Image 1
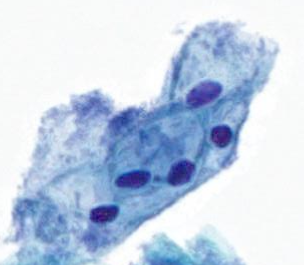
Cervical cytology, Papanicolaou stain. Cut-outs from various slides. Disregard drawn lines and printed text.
Read as shift in flora suggestive of bacterial vaginosis.
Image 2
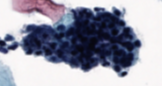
Atypical endocervical cells, not otherwise specified.
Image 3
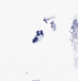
Neutrophil(s).
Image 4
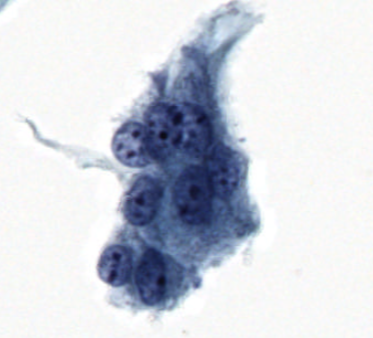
This shows atypical glandular cells, favor neoplastic (AGC-FN).
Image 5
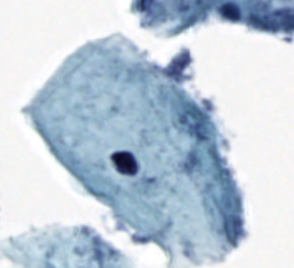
Read as superficial squamous cell(s).
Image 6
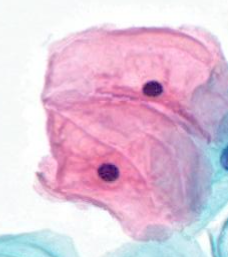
Interpretation: superficial squamous cell(s).
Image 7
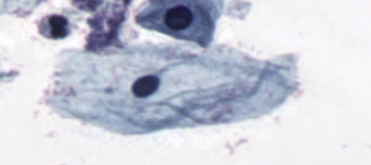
Interpretation: superficial squamous cell(s).
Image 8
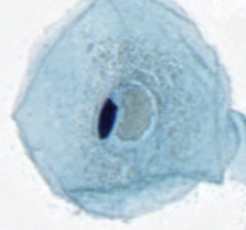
The finding here is superficial squamous cell(s).